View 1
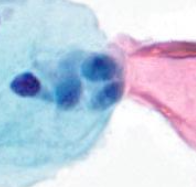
Cervical Pap test under the microscope.
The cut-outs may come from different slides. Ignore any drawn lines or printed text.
Read as Trichomonas vaginalis.
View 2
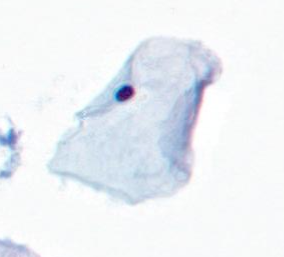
Read as superficial squamous cell(s).
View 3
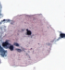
Seen here: superficial squamous cell(s) (category: normal cellular component).